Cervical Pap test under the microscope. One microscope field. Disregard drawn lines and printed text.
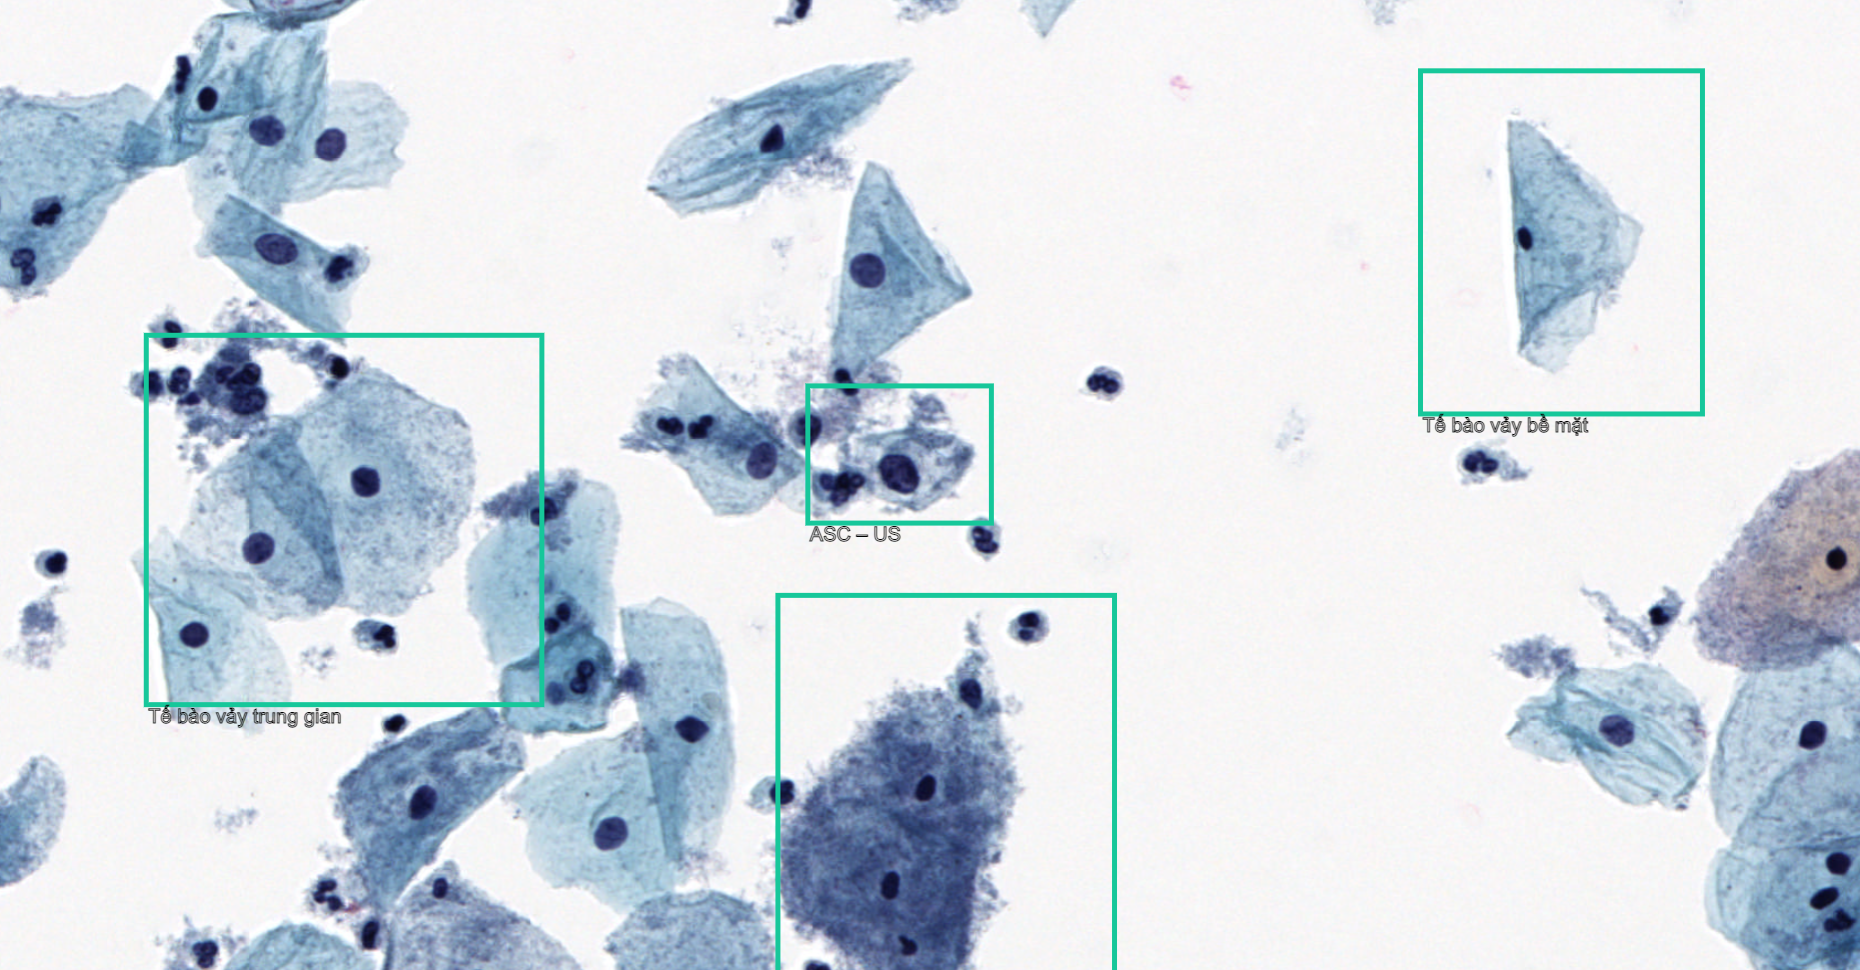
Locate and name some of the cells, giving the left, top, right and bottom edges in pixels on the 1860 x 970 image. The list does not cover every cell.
- left=146, top=0, right=544, bottom=296: intermediate squamous cell(s)
- left=146, top=335, right=542, bottom=705: Gardnerella vaginalis
- left=332, top=635, right=575, bottom=908: Gardnerella vaginalis
- left=778, top=595, right=1115, bottom=970: Gardnerella vaginalis
- left=808, top=386, right=991, bottom=523: ASC-US
- left=1403, top=560, right=1816, bottom=921: intermediate squamous cell(s)
- left=1421, top=71, right=1702, bottom=414: superficial squamous cell(s)